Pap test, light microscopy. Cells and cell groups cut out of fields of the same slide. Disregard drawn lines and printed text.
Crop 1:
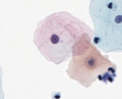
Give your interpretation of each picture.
Superficial squamous cell(s).
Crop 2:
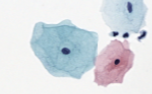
Seen here: superficial squamous cell(s) (category: normal cellular component).